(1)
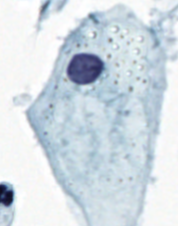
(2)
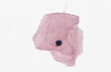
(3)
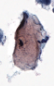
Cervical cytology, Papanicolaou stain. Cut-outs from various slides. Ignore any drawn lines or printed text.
Image 1: intermediate squamous cell(s)
Image 2: superficial squamous cell(s)
Image 3: superficial squamous cell(s)